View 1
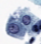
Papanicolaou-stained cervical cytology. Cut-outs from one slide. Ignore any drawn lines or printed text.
The finding here is squamous cell(s) with repair.
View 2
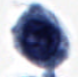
Basal cell(s).
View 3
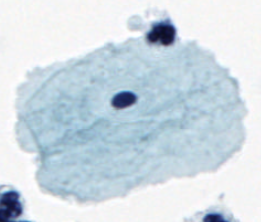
Interpretation: superficial squamous cell(s).
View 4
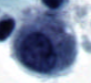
Seen here: basal cell(s) (category: normal cellular component).
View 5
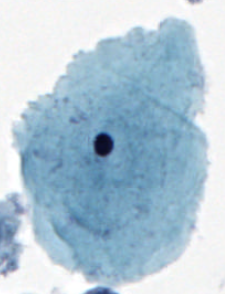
Seen here: superficial squamous cell(s) (category: normal cellular component).
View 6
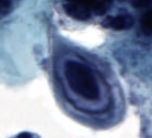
This shows LSIL.
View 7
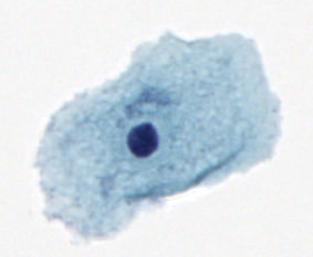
The finding here is intermediate squamous cell(s).
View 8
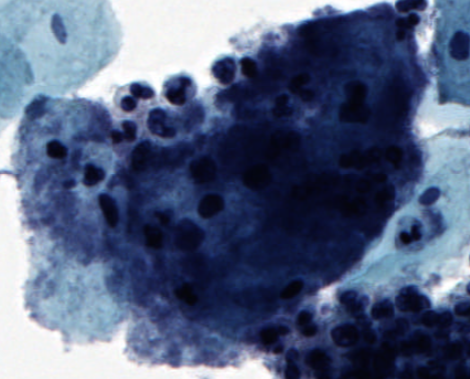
This shows Gardnerella vaginalis.